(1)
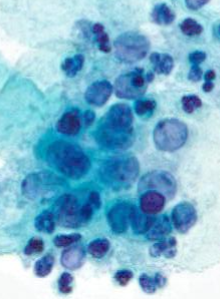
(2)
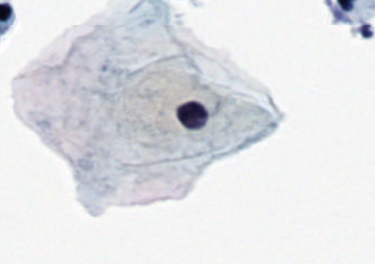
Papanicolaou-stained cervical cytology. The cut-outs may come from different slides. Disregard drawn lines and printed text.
{"image_1": "endocervical cell(s)", "image_2": "superficial squamous cell(s)"}